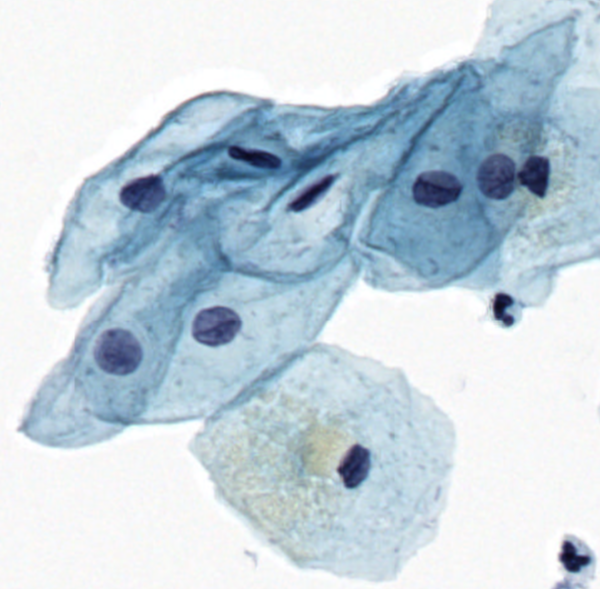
Cervical cytology, Papanicolaou stain.
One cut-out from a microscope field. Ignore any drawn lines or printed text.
Interpretation: intermediate squamous cell(s).